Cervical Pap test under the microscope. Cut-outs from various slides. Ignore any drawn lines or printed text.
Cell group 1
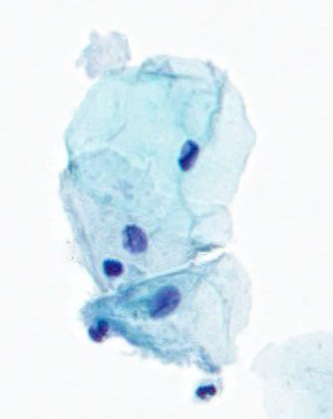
Seen here: intermediate squamous cell(s) (category: normal cellular component).
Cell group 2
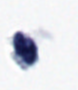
The finding here is polymorphonuclear neutrophil(s).